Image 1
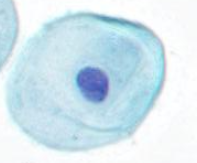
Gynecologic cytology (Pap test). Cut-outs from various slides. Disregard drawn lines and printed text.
Finding: intermediate squamous cell(s)
Category: normal cellular component
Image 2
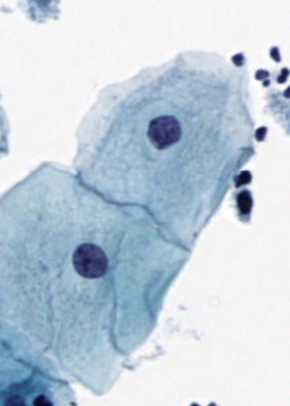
Finding: intermediate squamous cell(s)
Category: normal cellular component
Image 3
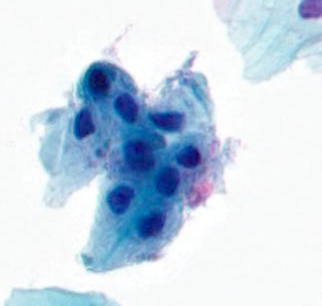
Finding: squamous metaplasia
Category: non-neoplastic finding